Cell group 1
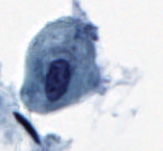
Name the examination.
Cervical Pap test under the microscope.
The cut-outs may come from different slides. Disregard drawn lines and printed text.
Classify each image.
Squamous metaplasia. Category: non-neoplastic finding.
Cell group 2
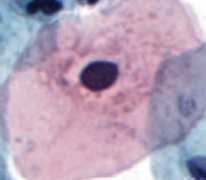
Read as superficial squamous cell(s).
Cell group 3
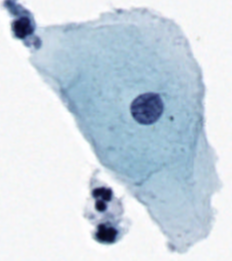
Read as intermediate squamous cell(s).
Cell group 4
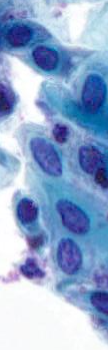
Seen here: parabasal cell(s) (category: normal cellular component).
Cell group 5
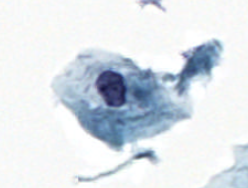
This shows intermediate squamous cell(s).
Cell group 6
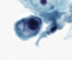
Low-grade squamous intraepithelial lesion (LSIL).
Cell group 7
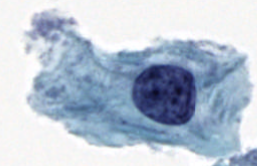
Low-grade squamous intraepithelial lesion (LSIL). Category: epithelial cell abnormality, squamous.
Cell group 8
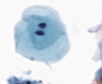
Intermediate squamous cell(s). Category: normal cellular component.